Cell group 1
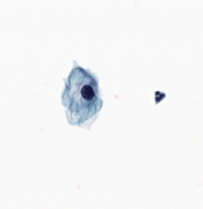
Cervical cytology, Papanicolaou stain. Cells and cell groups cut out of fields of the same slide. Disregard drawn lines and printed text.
Read as low-grade squamous intraepithelial lesion (LSIL).
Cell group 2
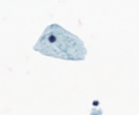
Intermediate squamous cell(s).